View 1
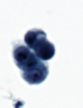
Pap test, light microscopy.
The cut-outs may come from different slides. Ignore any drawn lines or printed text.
Finding: atypical endocervical cells, not otherwise specified
Category: epithelial cell abnormality, glandular
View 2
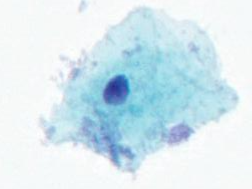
Finding: intermediate squamous cell(s)
Category: normal cellular component
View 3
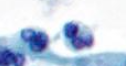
Finding: polymorphonuclear neutrophil(s)
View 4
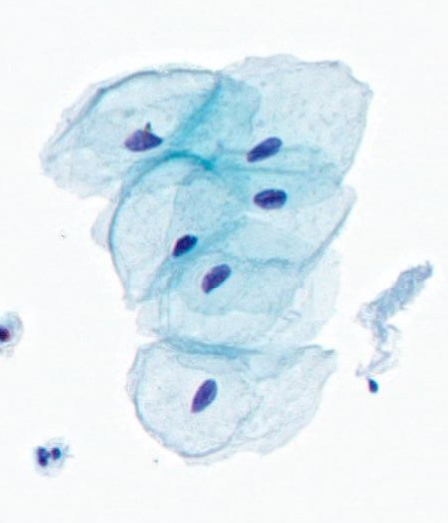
Finding: superficial squamous cell(s)
Category: normal cellular component